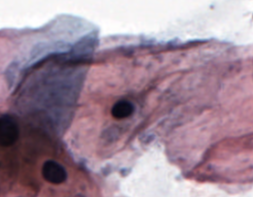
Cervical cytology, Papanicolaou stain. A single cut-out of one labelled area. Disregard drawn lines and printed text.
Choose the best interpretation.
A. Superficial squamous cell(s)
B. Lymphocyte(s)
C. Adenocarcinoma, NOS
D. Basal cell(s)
A. Superficial squamous cell(s)